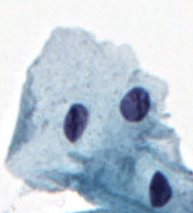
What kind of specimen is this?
Pap test, light microscopy.
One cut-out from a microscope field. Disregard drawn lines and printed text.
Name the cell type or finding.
Intermediate squamous cell(s). Category: normal cellular component.